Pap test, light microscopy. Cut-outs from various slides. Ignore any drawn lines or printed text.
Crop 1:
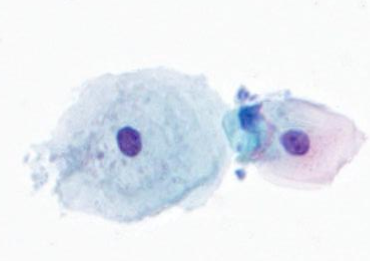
Read as intermediate squamous cell(s).
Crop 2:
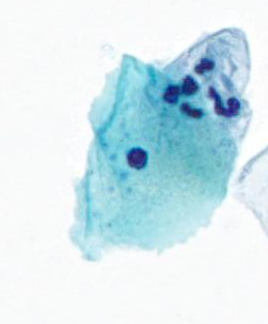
This shows superficial squamous cell(s).
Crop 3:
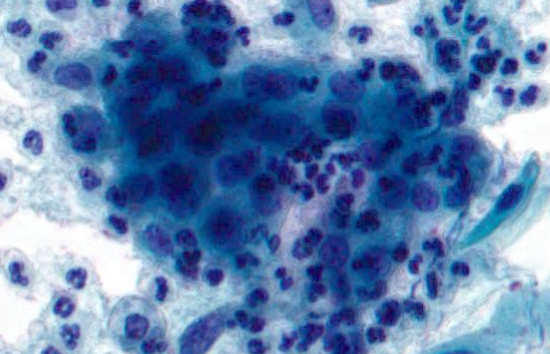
Seen here: HSIL (category: epithelial cell abnormality, squamous).
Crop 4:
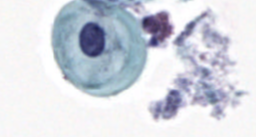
Read as parabasal cell(s).
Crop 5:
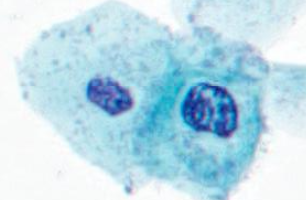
The finding here is low-grade squamous intraepithelial lesion (LSIL).
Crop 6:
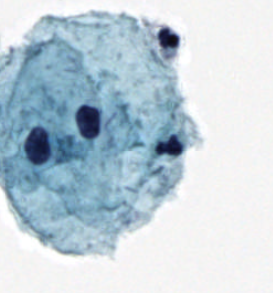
Interpretation: intermediate squamous cell(s).